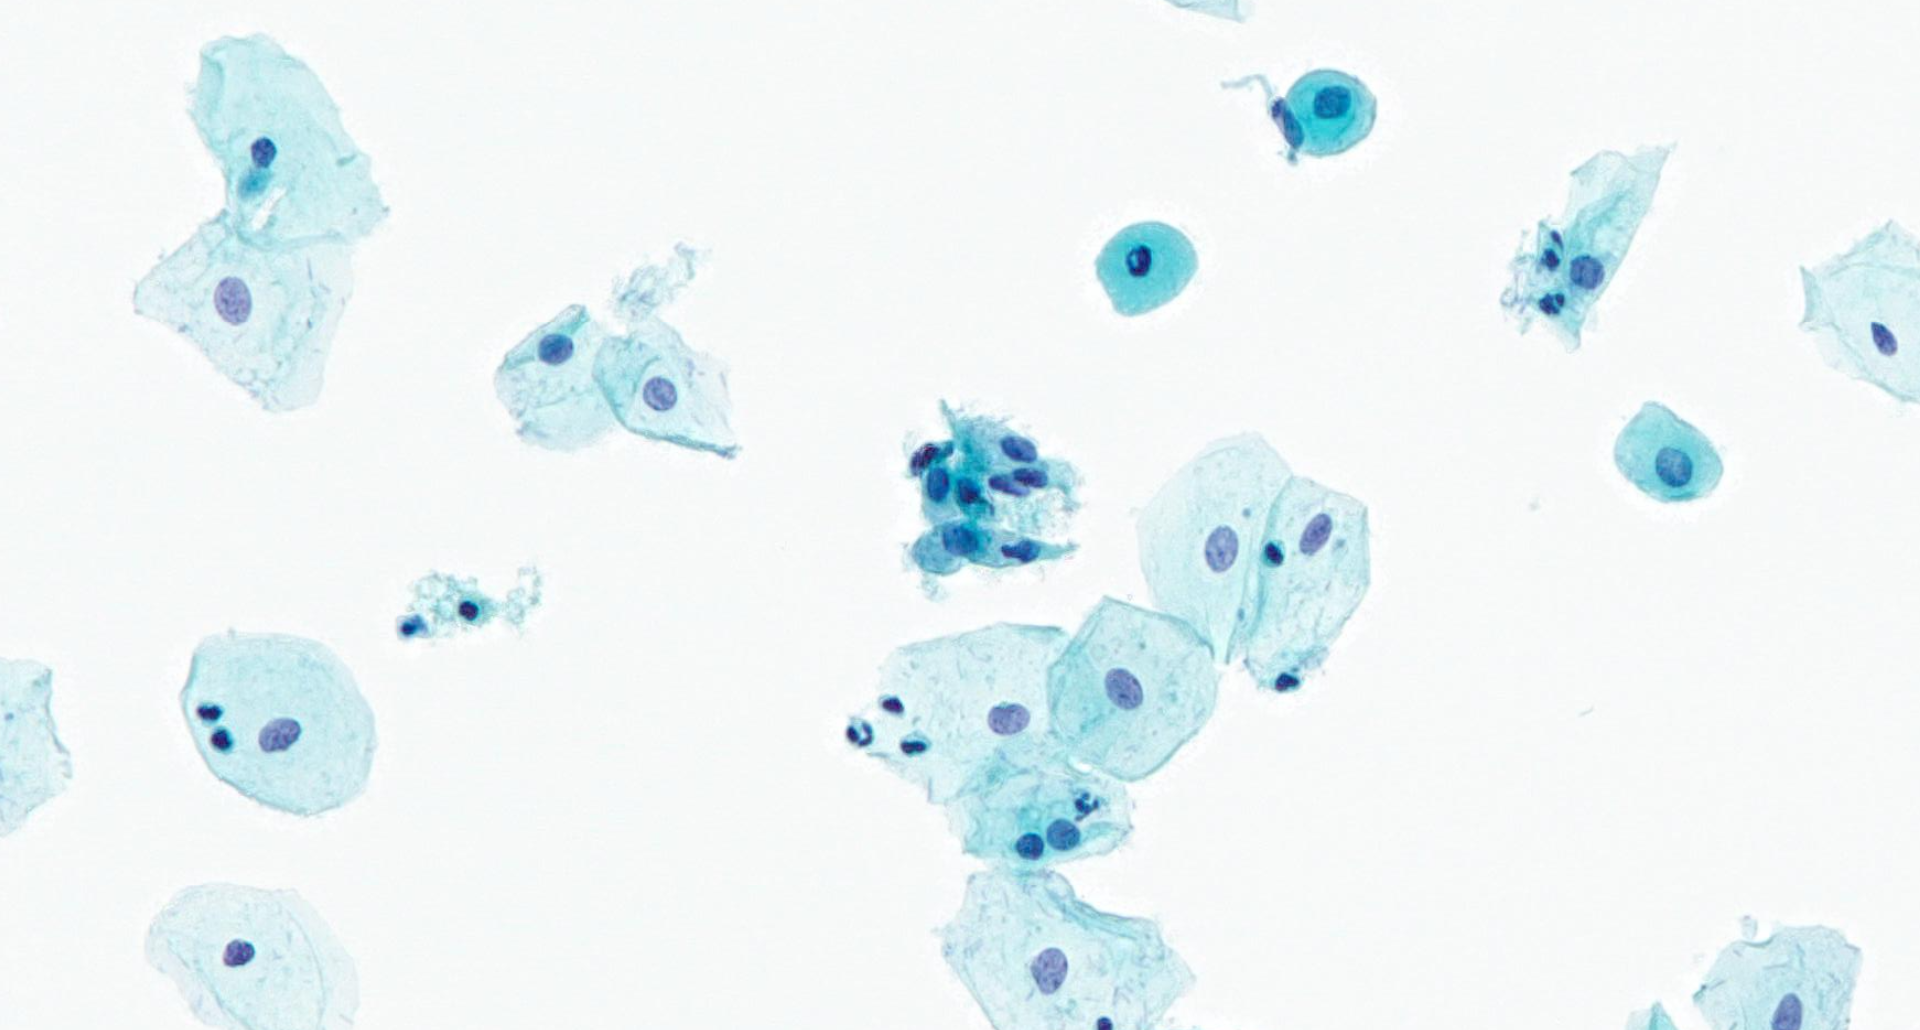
Pap test, light microscopy.
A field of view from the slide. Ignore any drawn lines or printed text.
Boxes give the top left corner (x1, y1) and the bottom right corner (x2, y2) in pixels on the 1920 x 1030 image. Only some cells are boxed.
1. Superficial squamous cell(s): x1=145, y1=12, x2=471, y2=269
2. Squamous metaplasia: x1=1047, y1=202, x2=1238, y2=337
3. Squamous metaplasia: x1=1584, y1=361, x2=1783, y2=562